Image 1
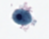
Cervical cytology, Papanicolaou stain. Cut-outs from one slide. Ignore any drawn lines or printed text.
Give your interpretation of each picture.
The finding here is basal cell(s).
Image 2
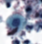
This shows parabasal cell(s).